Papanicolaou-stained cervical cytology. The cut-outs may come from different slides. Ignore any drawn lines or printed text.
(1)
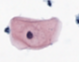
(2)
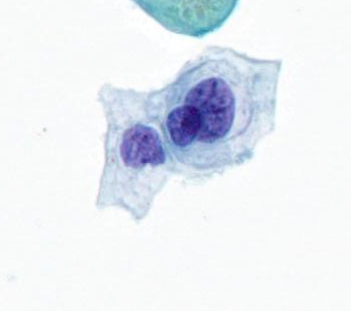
Image 1: superficial squamous cell(s)
Image 2: LSIL